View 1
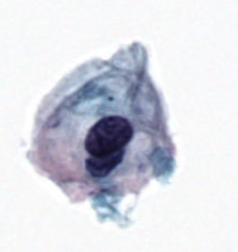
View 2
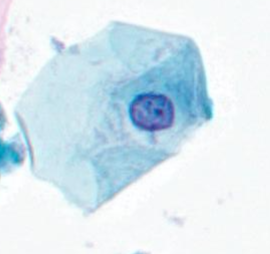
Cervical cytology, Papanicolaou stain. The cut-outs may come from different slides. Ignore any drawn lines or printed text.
View 1: low-grade squamous intraepithelial lesion (LSIL)
View 2: intermediate squamous cell(s)